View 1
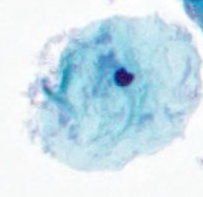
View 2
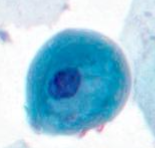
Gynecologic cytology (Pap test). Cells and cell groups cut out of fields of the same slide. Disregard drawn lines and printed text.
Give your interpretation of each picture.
View 1: superficial squamous cell(s)
View 2: parabasal cell(s)